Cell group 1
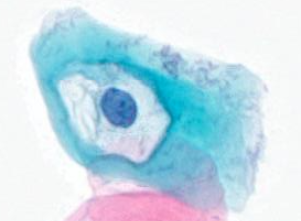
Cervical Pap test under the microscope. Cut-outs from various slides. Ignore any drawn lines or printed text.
{"finding": "LSIL", "category": "epithelial cell abnormality, squamous"}
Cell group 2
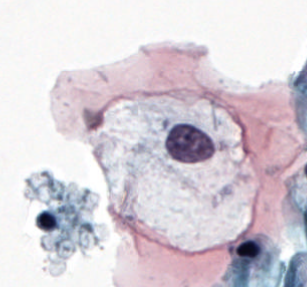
{"finding": "LSIL", "category": "epithelial cell abnormality, squamous"}
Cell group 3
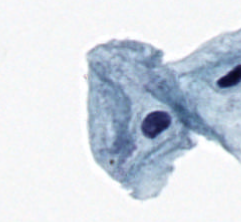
{"finding": "intermediate squamous cell(s)", "category": "normal cellular component"}
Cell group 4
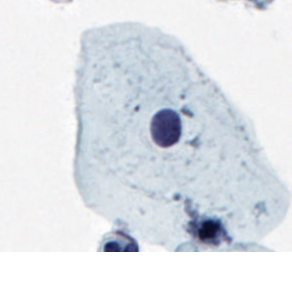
{"finding": "intermediate squamous cell(s)", "category": "normal cellular component"}